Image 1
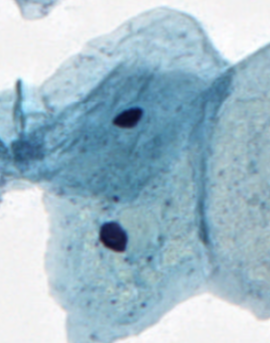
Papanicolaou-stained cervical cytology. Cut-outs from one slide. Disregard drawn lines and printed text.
Finding: superficial squamous cell(s)
Category: normal cellular component
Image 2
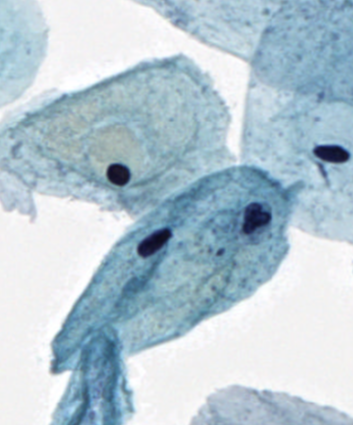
Finding: superficial squamous cell(s)
Category: normal cellular component
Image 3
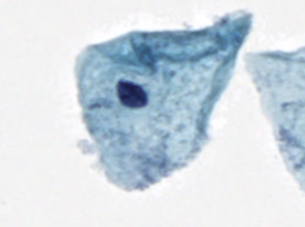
Finding: intermediate squamous cell(s)
Category: normal cellular component
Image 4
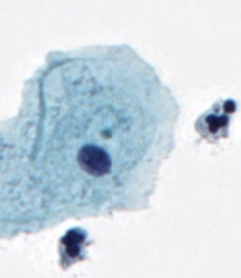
Finding: intermediate squamous cell(s)
Category: normal cellular component
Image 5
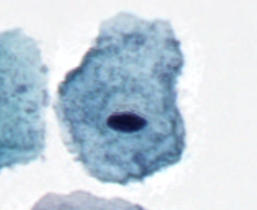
Finding: intermediate squamous cell(s)
Category: normal cellular component